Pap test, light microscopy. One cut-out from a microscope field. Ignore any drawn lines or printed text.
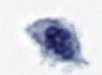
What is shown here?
Read as neutrophil(s).